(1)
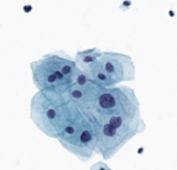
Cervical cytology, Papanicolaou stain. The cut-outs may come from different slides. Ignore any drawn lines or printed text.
{"finding": "ASC-US", "category": "epithelial cell abnormality, squamous"}
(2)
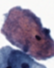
{"finding": "Gardnerella vaginalis", "category": "organism"}
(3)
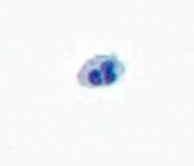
{"finding": "neutrophil(s)"}
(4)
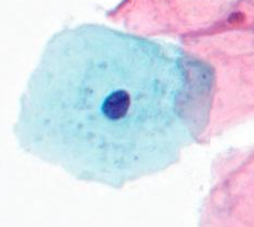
{"finding": "intermediate squamous cell(s)", "category": "normal cellular component"}
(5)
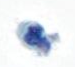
{"finding": "neutrophil(s)"}
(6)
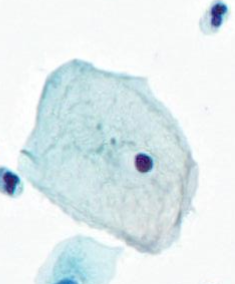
{"finding": "superficial squamous cell(s)", "category": "normal cellular component"}